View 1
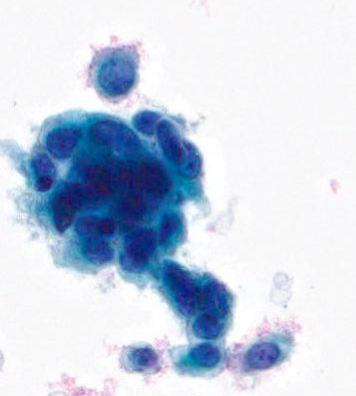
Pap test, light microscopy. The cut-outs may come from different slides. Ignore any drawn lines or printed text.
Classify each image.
Read as high-grade squamous intraepithelial lesion (HSIL).
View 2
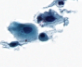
Seen here: parabasal cell(s) (category: normal cellular component).
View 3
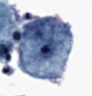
Shift in flora suggestive of bacterial vaginosis. Category: organism.
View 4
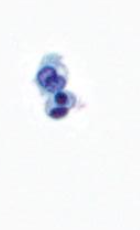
Polymorphonuclear neutrophil(s).
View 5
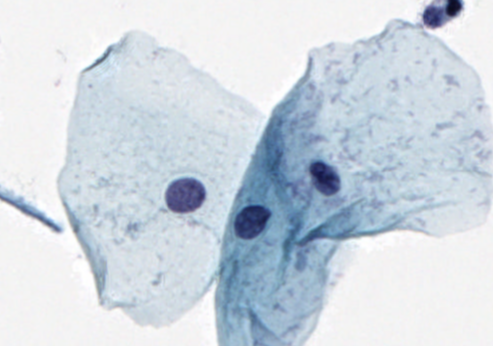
Seen here: intermediate squamous cell(s) (category: normal cellular component).